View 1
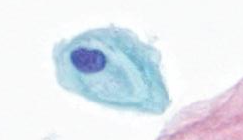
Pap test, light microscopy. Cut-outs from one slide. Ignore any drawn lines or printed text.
Parabasal cell(s).
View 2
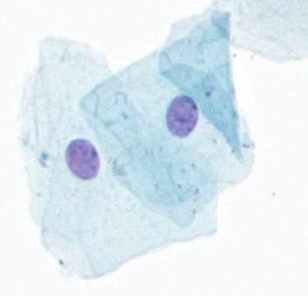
Seen here: intermediate squamous cell(s) (category: normal cellular component).
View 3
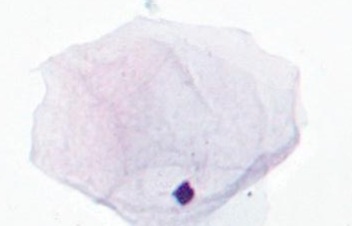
Superficial squamous cell(s). Category: normal cellular component.
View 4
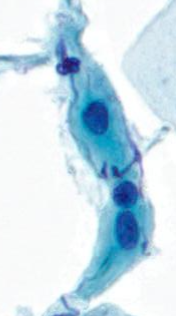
Squamous metaplasia.
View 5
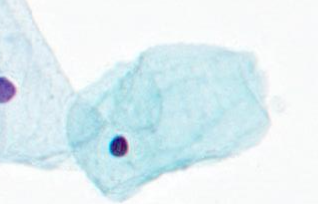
Interpretation: superficial squamous cell(s).